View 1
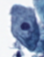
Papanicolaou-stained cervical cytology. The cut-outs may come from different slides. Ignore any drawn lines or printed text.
{"finding": "Gardnerella vaginalis", "category": "organism"}
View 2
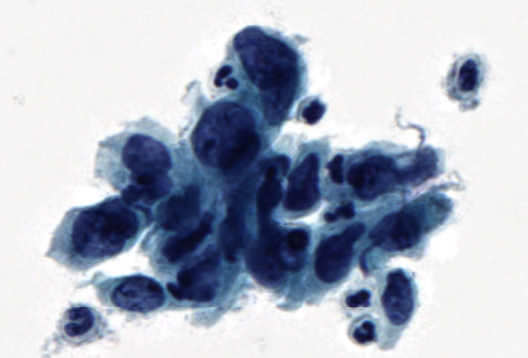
{"finding": "ASC-H", "category": "epithelial cell abnormality, squamous"}